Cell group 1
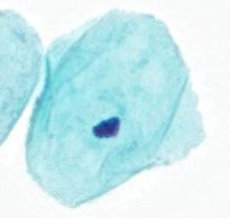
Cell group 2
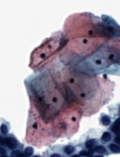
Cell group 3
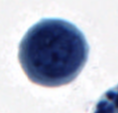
Cervical cytology, Papanicolaou stain.
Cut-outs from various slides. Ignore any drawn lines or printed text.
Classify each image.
Cell group 1: superficial squamous cell(s)
Cell group 2: superficial squamous cell(s)
Cell group 3: ASC-H